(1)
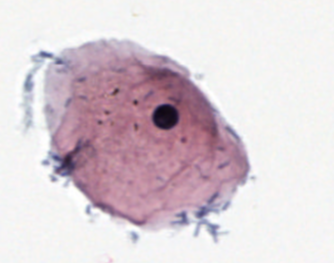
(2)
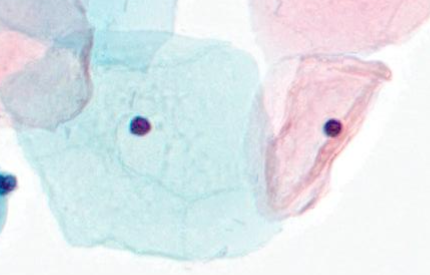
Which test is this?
Cervical Pap test under the microscope.
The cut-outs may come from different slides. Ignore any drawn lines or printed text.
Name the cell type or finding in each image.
Image 1: superficial squamous cell(s)
Image 2: superficial squamous cell(s)